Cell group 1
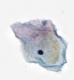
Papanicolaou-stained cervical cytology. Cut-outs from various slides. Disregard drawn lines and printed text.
Superficial squamous cell(s). Category: normal cellular component.
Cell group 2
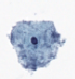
Seen here: shift in flora suggestive of bacterial vaginosis (category: organism).
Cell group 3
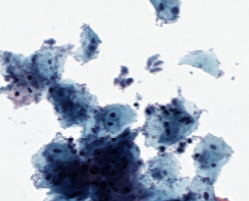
Read as shift in flora suggestive of bacterial vaginosis.
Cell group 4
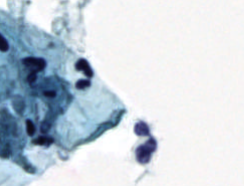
Read as neutrophil(s).
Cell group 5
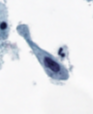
Read as squamous metaplasia.
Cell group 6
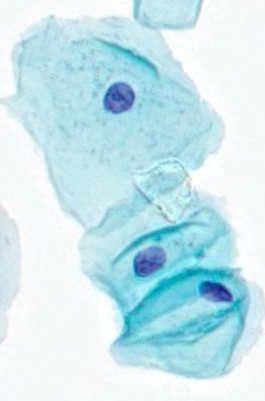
Intermediate squamous cell(s).